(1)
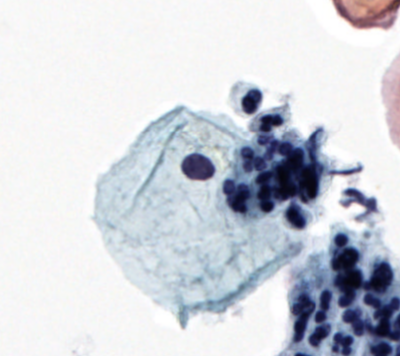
Papanicolaou-stained cervical cytology.
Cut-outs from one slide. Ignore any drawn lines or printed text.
This shows intermediate squamous cell(s).
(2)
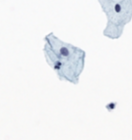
Intermediate squamous cell(s).